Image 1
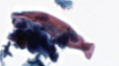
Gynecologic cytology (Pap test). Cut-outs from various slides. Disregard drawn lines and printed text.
Seen here: keratotic change (category: non-neoplastic finding).
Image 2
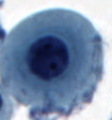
Interpretation: parabasal cell(s).
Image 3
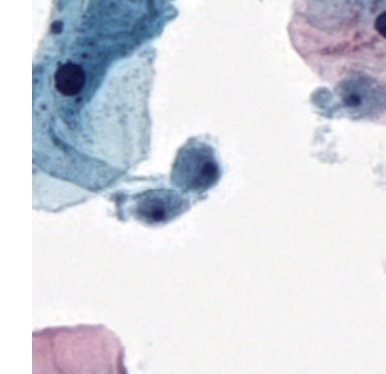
This shows Trichomonas vaginalis.
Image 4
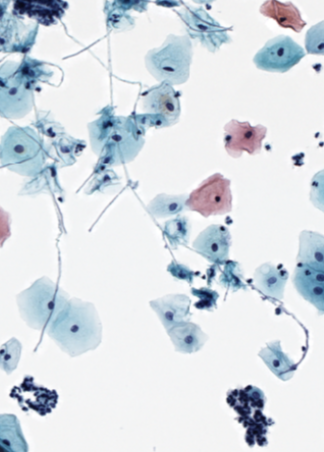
Seen here: Candida spp. (category: organism).
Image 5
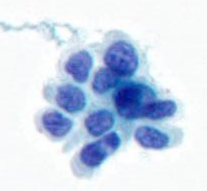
Atypical squamous cells, cannot exclude HSIL (ASC-H). Category: epithelial cell abnormality, squamous.
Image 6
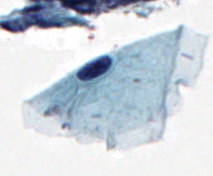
Intermediate squamous cell(s).